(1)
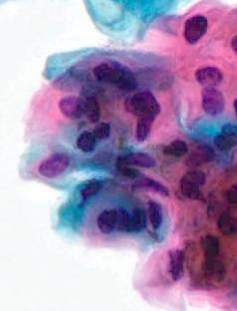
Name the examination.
Papanicolaou-stained cervical cytology.
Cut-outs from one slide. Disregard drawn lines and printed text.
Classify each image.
Interpretation: atypical squamous cells of undetermined significance (ASC-US).
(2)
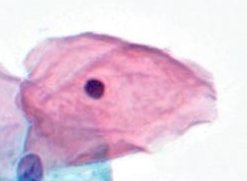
This shows superficial squamous cell(s).
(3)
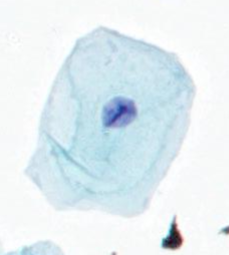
Intermediate squamous cell(s). Category: normal cellular component.